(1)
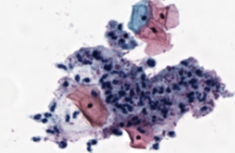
Cervical Pap test under the microscope.
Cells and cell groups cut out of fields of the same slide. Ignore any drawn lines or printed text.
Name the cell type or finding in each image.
Interpretation: shift in flora suggestive of bacterial vaginosis.
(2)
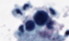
The finding here is HSIL.
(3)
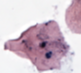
Interpretation: shift in flora suggestive of bacterial vaginosis.